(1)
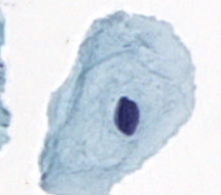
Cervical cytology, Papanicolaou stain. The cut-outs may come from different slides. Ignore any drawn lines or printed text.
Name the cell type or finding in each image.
Interpretation: intermediate squamous cell(s).
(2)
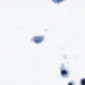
Interpretation: Trichomonas vaginalis.
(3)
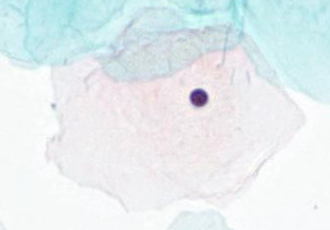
Superficial squamous cell(s). Category: normal cellular component.
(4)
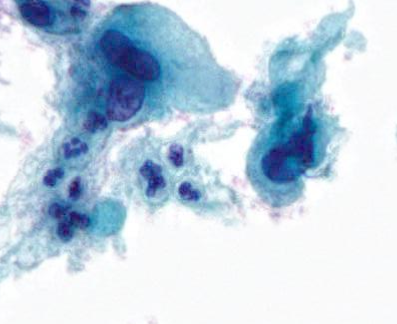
Atypical squamous cells, cannot exclude HSIL (ASC-H). Category: epithelial cell abnormality, squamous.